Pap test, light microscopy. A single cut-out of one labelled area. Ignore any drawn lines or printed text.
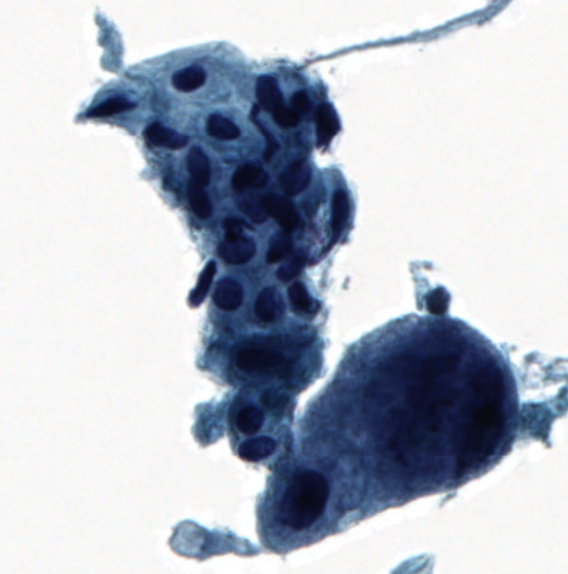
The finding here is atypical squamous cells of undetermined significance (ASC-US).